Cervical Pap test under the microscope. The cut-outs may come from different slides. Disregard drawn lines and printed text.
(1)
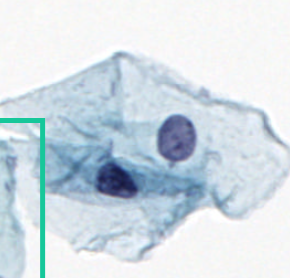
The finding here is intermediate squamous cell(s).
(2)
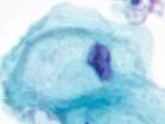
Superficial squamous cell(s).
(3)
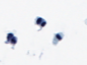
This shows polymorphonuclear neutrophil(s).